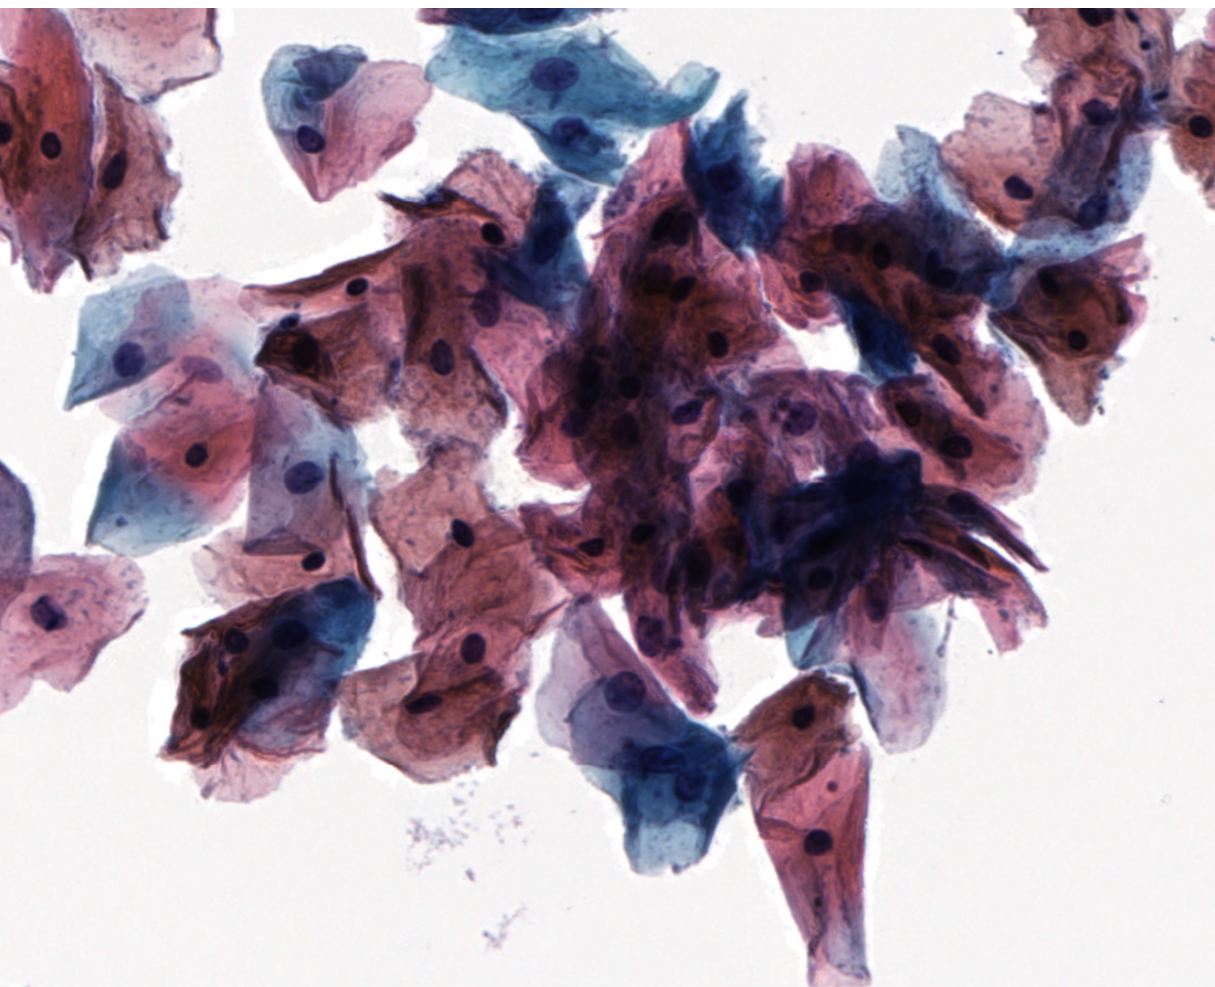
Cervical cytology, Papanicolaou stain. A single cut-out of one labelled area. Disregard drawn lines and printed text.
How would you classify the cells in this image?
Candida spp. Category: organism.